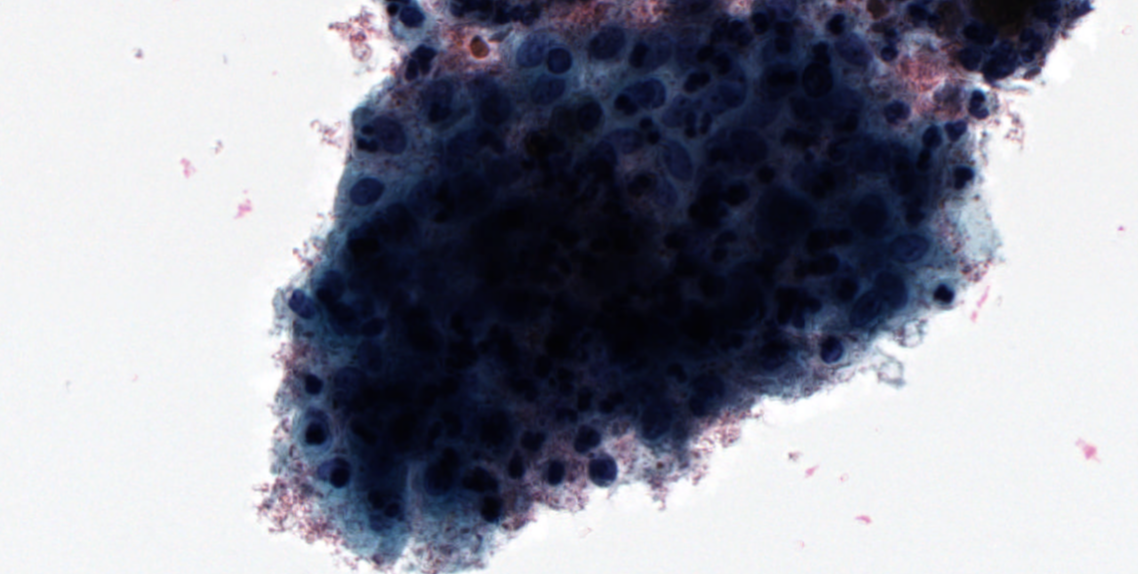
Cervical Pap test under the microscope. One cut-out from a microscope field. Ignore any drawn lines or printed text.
Finding: parabasal cell(s)
Category: normal cellular component